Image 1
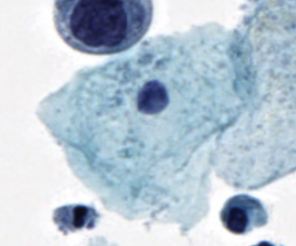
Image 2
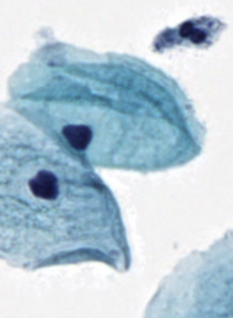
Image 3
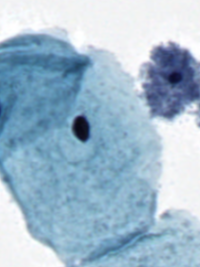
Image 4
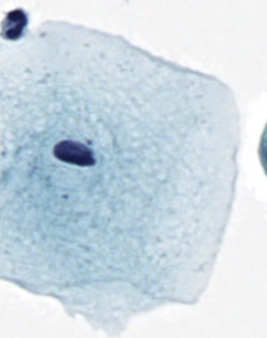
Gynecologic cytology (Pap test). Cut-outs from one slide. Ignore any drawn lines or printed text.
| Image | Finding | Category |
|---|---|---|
| 1 | intermediate squamous cell(s) | normal cellular component |
| 2 | intermediate squamous cell(s) | normal cellular component |
| 3 | superficial squamous cell(s) | normal cellular component |
| 4 | superficial squamous cell(s) | normal cellular component |